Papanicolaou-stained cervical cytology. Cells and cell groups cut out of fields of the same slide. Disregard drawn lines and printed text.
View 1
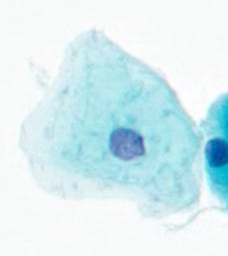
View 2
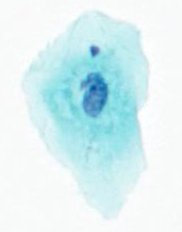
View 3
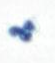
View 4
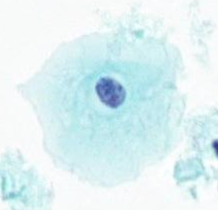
View 1: intermediate squamous cell(s)
View 2: intermediate squamous cell(s)
View 3: neutrophil(s)
View 4: intermediate squamous cell(s)